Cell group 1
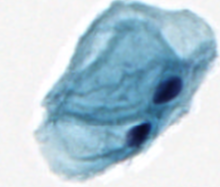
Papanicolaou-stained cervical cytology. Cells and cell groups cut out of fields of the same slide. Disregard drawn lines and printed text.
Read as superficial squamous cell(s).
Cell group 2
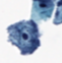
The finding here is shift in flora suggestive of bacterial vaginosis.
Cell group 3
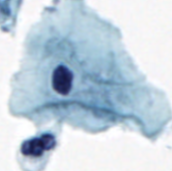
The finding here is superficial squamous cell(s).
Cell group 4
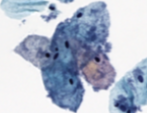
Read as shift in flora suggestive of bacterial vaginosis.
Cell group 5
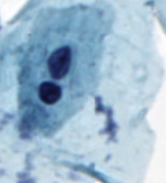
Interpretation: superficial squamous cell(s).
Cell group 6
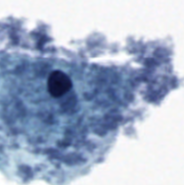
Read as shift in flora suggestive of bacterial vaginosis.